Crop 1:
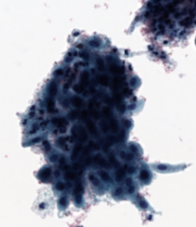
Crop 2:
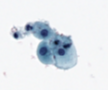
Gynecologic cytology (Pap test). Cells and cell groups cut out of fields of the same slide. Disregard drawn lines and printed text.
Crop 1: parabasal cell(s)
Crop 2: parabasal cell(s)